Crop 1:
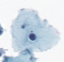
Cervical Pap test under the microscope.
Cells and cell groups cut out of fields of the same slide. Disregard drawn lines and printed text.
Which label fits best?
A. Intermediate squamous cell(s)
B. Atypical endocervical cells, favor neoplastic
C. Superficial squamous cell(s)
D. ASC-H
A. Intermediate squamous cell(s)
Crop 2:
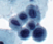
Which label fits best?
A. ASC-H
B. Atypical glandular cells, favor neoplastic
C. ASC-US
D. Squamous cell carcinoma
A. ASC-H